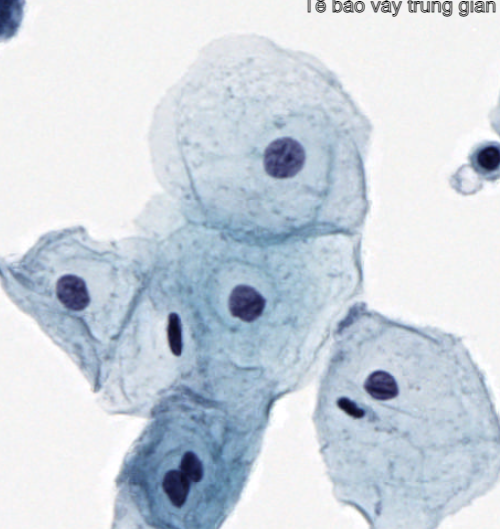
Papanicolaou-stained cervical cytology.
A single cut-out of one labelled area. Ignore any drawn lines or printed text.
This shows intermediate squamous cell(s).